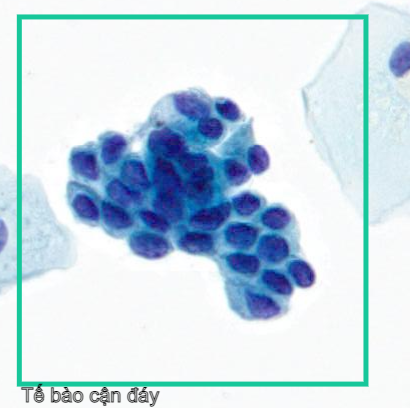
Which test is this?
Pap test, light microscopy.
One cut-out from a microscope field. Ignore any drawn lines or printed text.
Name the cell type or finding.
The finding here is ASC-H.